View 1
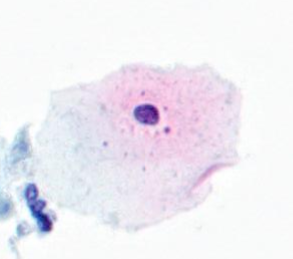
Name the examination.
Gynecologic cytology (Pap test).
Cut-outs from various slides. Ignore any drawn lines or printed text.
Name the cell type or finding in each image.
This shows superficial squamous cell(s).
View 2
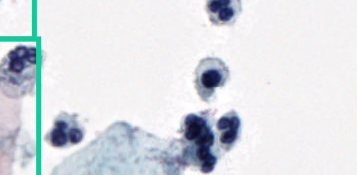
This shows polymorphonuclear neutrophil(s).
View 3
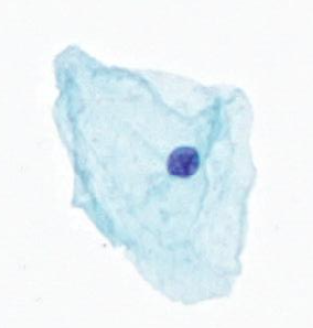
Seen here: intermediate squamous cell(s) (category: normal cellular component).
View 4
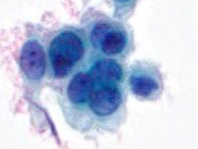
This shows high-grade squamous intraepithelial lesion (HSIL).
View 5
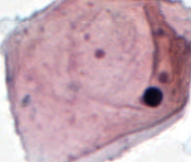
Interpretation: superficial squamous cell(s).
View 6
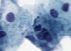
Candida spp.
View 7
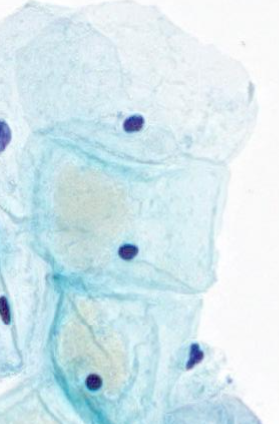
Superficial squamous cell(s). Category: normal cellular component.
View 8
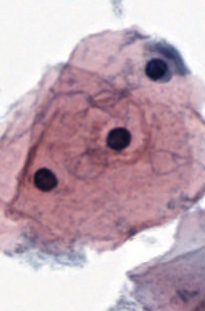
Read as superficial squamous cell(s).